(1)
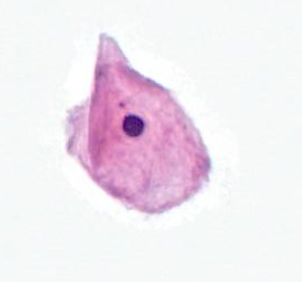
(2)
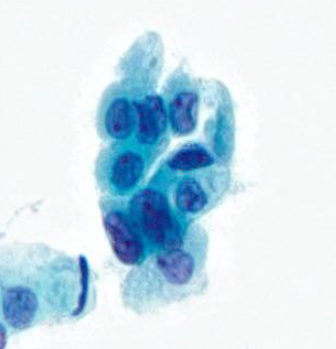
Cervical cytology, Papanicolaou stain.
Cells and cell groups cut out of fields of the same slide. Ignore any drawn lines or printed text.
Image 1: superficial squamous cell(s)
Image 2: LSIL